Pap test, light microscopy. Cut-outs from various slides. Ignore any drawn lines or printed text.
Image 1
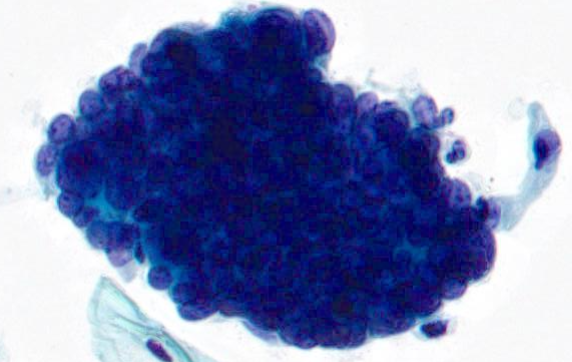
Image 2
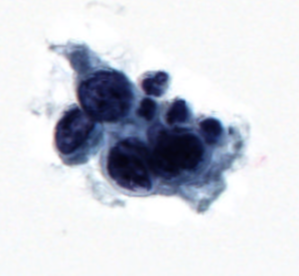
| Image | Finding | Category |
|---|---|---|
| 1 | atypical endocervical cells, NOS | epithelial cell abnormality, glandular |
| 2 | HSIL | epithelial cell abnormality, squamous |